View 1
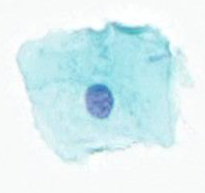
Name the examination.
Papanicolaou-stained cervical cytology.
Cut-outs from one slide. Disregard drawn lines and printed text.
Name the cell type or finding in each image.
Intermediate squamous cell(s).
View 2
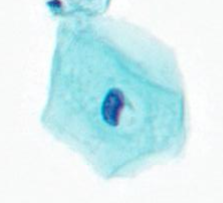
Read as intermediate squamous cell(s).